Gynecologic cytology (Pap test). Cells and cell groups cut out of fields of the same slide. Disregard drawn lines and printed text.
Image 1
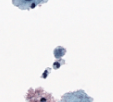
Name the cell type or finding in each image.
This shows Trichomonas vaginalis.
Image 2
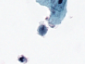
Read as Trichomonas vaginalis.
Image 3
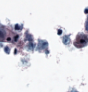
Interpretation: Trichomonas vaginalis.
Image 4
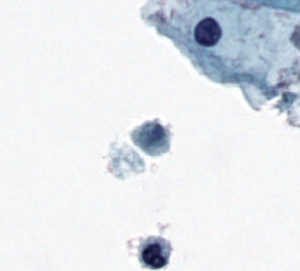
Trichomonas vaginalis. Category: organism.
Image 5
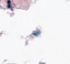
Interpretation: Trichomonas vaginalis.